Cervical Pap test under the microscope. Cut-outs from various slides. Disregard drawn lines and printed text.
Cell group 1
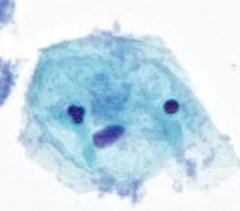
Seen here: shift in flora suggestive of bacterial vaginosis (category: organism).
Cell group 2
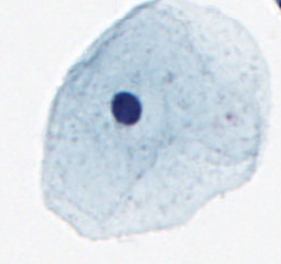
Intermediate squamous cell(s).
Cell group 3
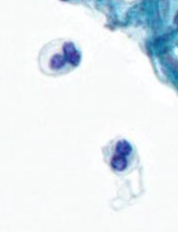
The finding here is polymorphonuclear neutrophil(s).
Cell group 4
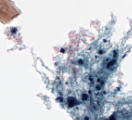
Read as fungal organisms morphologically consistent with Candida spp.
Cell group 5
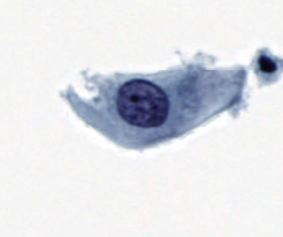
Squamous metaplasia. Category: non-neoplastic finding.
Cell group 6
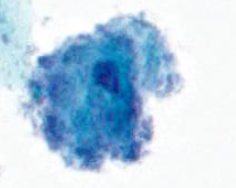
This shows shift in flora suggestive of bacterial vaginosis.
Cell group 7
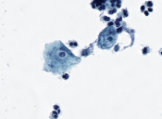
Squamous cell(s) with a perinuclear halo.
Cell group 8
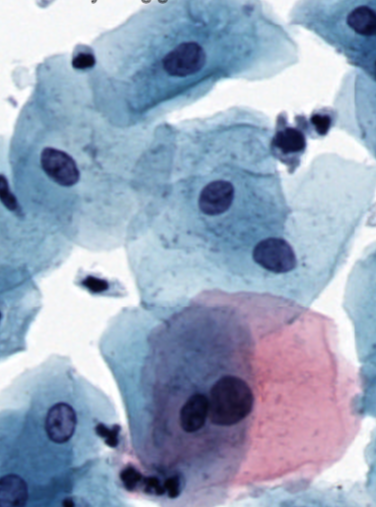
Intermediate squamous cell(s).